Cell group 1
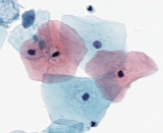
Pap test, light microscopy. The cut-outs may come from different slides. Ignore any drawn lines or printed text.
{"finding": "superficial squamous cell(s)", "category": "normal cellular component"}
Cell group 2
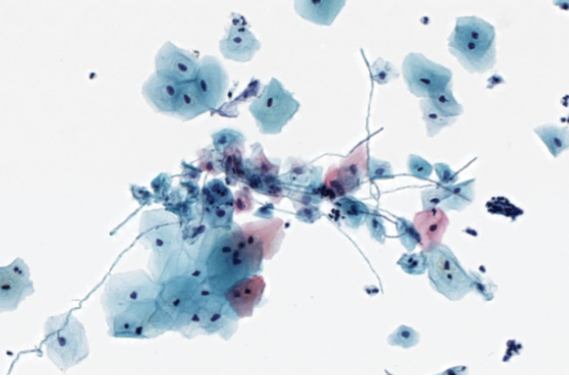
{"finding": "Candida spp.", "category": "organism"}
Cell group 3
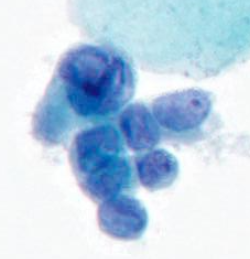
{"finding": "endocervical cell(s)", "category": "normal cellular component"}
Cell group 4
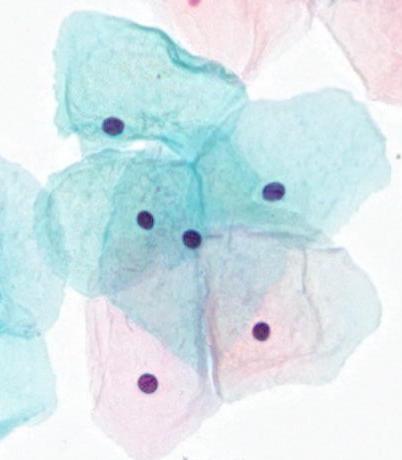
{"finding": "superficial squamous cell(s)", "category": "normal cellular component"}
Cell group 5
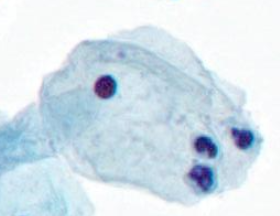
{"finding": "superficial squamous cell(s)", "category": "normal cellular component"}
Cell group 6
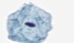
{"finding": "superficial squamous cell(s)", "category": "normal cellular component"}
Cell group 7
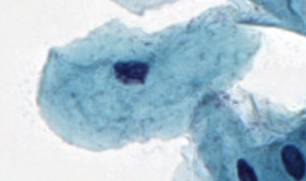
{"finding": "intermediate squamous cell(s)", "category": "normal cellular component"}
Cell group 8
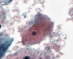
{"finding": "superficial squamous cell(s)", "category": "normal cellular component"}